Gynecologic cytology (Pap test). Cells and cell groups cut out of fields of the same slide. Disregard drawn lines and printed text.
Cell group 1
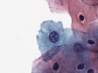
Atypical squamous cells of undetermined significance (ASC-US).
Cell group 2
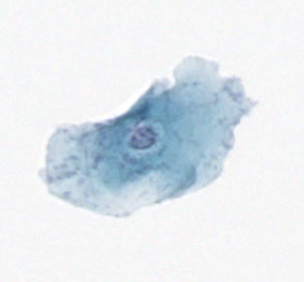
This shows squamous cell(s) with a perinuclear halo.
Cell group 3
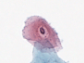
The finding here is squamous cell(s) with a perinuclear halo.